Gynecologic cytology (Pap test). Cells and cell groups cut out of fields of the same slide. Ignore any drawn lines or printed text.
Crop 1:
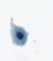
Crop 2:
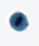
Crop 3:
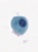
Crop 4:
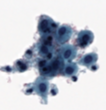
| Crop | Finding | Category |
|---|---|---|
| 1 | squamous metaplasia | non-neoplastic finding |
| 2 | parabasal cell(s) | normal cellular component |
| 3 | basal cell(s) | normal cellular component |
| 4 | squamous metaplasia | non-neoplastic finding |